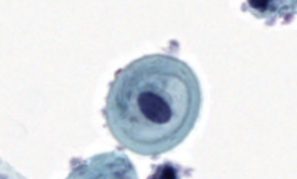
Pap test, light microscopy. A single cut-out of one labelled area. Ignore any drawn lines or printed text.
{"finding": "parabasal cell(s)", "category": "normal cellular component"}